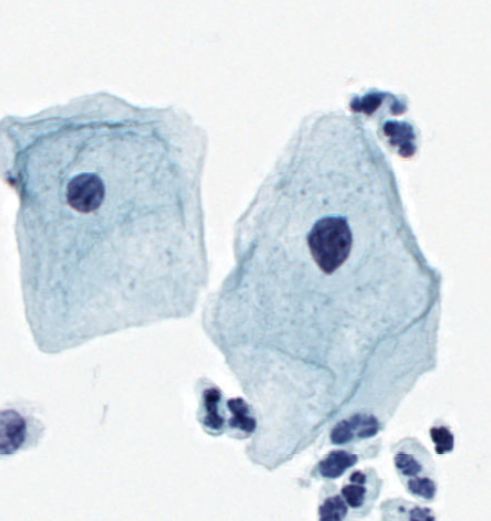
Gynecologic cytology (Pap test).
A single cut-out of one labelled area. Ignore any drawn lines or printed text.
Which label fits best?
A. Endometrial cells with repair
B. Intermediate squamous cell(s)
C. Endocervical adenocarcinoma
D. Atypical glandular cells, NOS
B. Intermediate squamous cell(s)